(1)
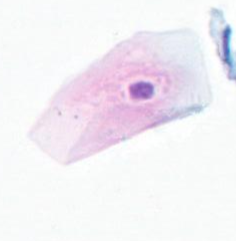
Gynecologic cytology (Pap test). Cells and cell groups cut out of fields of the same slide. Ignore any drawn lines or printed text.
{"finding": "squamous cell(s) with a perinuclear halo"}
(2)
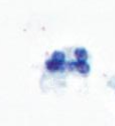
{"finding": "neutrophil(s)"}
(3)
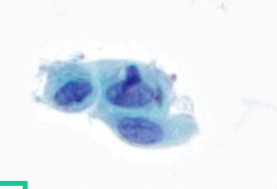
{"finding": "squamous metaplasia", "category": "non-neoplastic finding"}
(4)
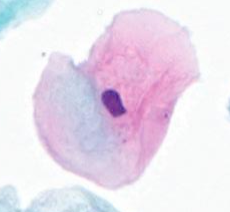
{"finding": "superficial squamous cell(s)", "category": "normal cellular component"}